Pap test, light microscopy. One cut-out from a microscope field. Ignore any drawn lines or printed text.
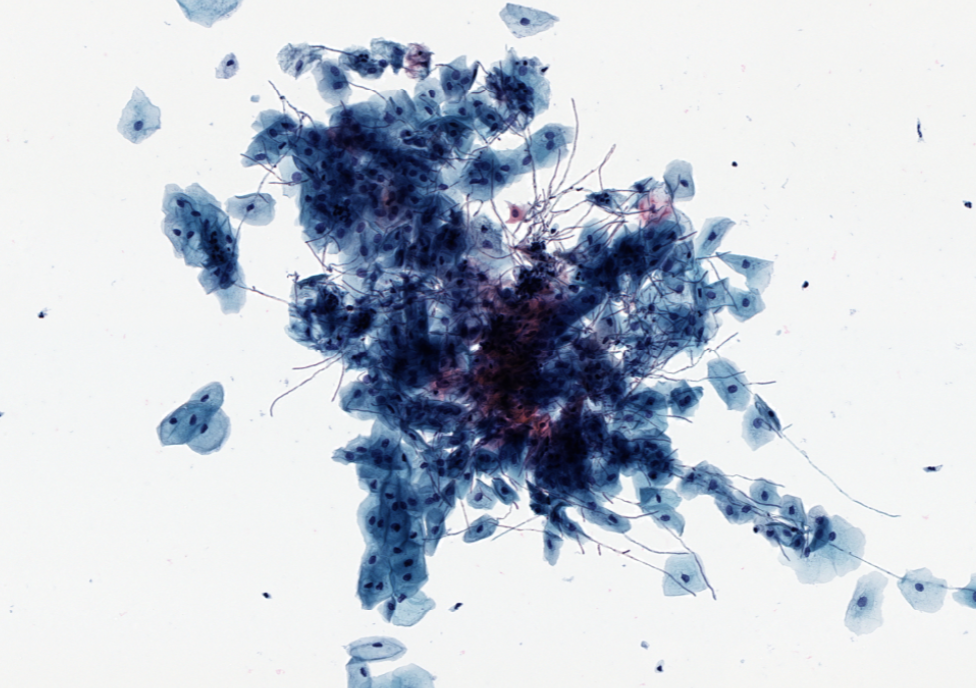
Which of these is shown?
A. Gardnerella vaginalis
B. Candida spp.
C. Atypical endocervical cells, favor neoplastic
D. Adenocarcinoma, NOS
B. Candida spp.